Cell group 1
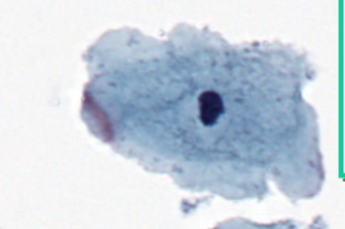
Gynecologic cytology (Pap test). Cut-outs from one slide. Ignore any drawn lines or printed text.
The finding here is superficial squamous cell(s).
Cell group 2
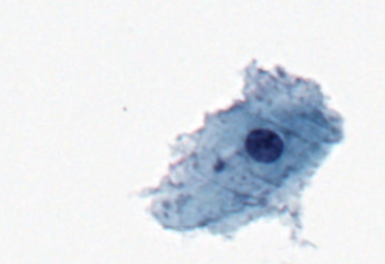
The finding here is intermediate squamous cell(s).
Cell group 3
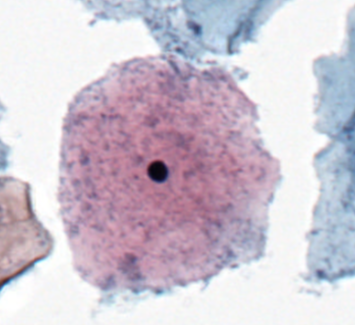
Interpretation: shift in flora suggestive of bacterial vaginosis.
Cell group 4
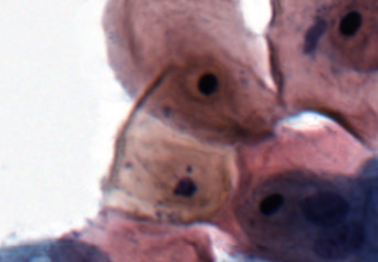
Superficial squamous cell(s).
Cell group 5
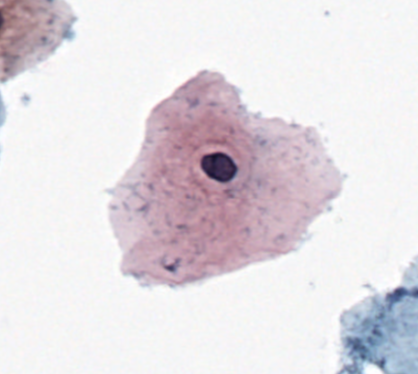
Read as squamous cell(s) with a perinuclear halo.
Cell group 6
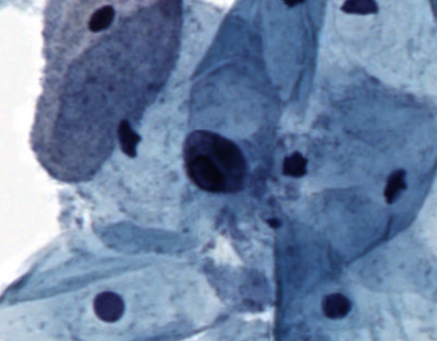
Interpretation: atypical squamous cells of undetermined significance (ASC-US).
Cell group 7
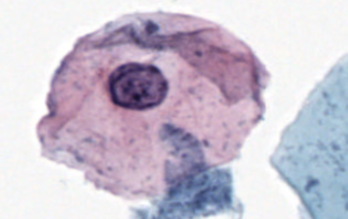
Read as atypical squamous cells of undetermined significance (ASC-US).
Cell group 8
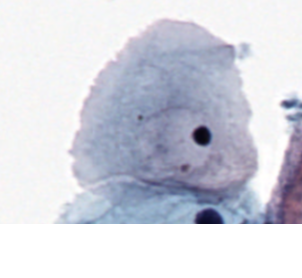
Seen here: superficial squamous cell(s) (category: normal cellular component).